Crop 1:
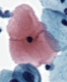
Cervical cytology, Papanicolaou stain.
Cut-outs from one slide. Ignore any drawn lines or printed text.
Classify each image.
The finding here is superficial squamous cell(s).
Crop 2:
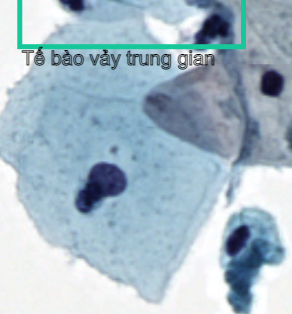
Intermediate squamous cell(s).
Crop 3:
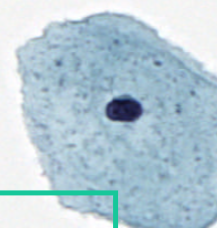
Interpretation: intermediate squamous cell(s).
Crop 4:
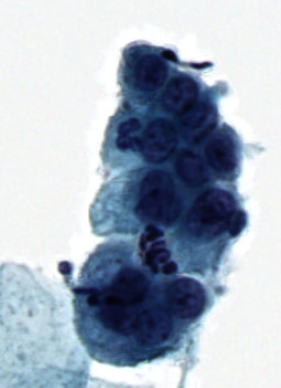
Seen here: endocervical cell(s) (category: normal cellular component).
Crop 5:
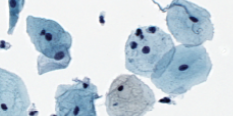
Intermediate squamous cell(s). Category: normal cellular component.